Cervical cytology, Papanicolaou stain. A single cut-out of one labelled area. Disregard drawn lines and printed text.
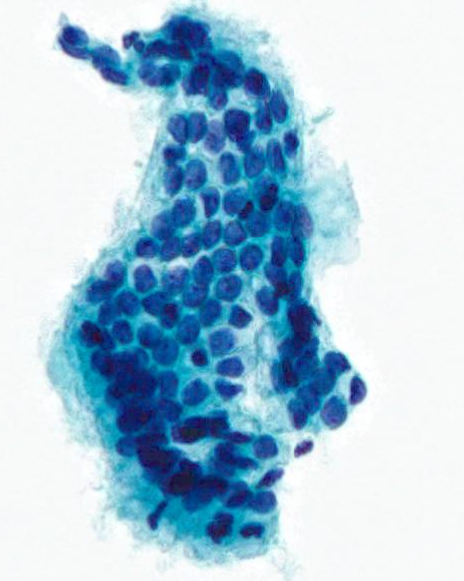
This shows endocervical glandular cell(s).